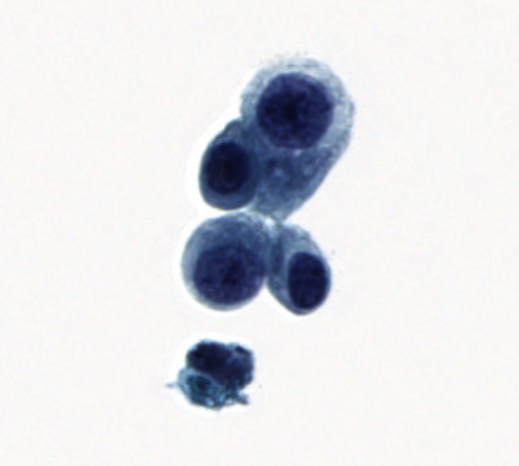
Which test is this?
Cervical cytology, Papanicolaou stain.
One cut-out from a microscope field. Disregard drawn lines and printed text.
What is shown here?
Atypical glandular cells, favor neoplastic. Category: epithelial cell abnormality, glandular.